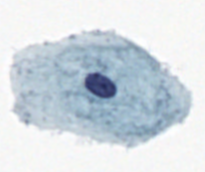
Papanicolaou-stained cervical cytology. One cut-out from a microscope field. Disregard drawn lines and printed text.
{"finding": "intermediate squamous cell(s)", "category": "normal cellular component"}